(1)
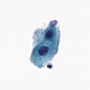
Cervical cytology, Papanicolaou stain.
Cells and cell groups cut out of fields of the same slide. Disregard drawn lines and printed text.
Interpretation: LSIL.
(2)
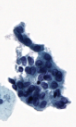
HSIL.